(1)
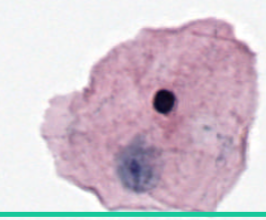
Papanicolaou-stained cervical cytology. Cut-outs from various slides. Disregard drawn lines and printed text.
{"finding": "Gardnerella vaginalis", "category": "organism"}
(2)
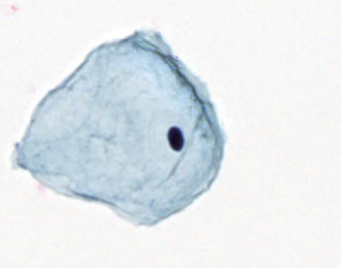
{"finding": "superficial squamous cell(s)", "category": "normal cellular component"}
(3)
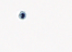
{"finding": "neutrophil(s)"}
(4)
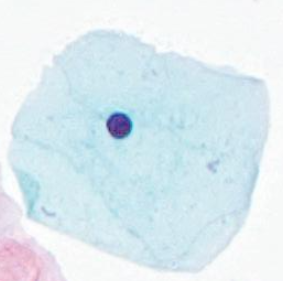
{"finding": "superficial squamous cell(s)", "category": "normal cellular component"}
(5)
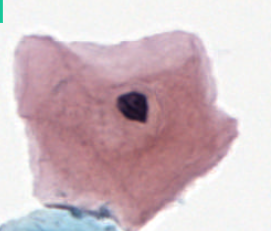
{"finding": "superficial squamous cell(s)", "category": "normal cellular component"}
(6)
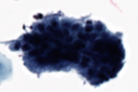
{"finding": "endocervical cell(s)", "category": "normal cellular component"}